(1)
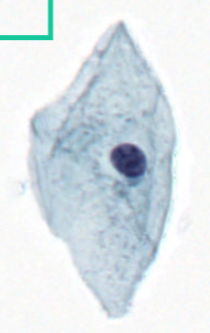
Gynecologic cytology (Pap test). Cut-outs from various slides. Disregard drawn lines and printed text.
Intermediate squamous cell(s). Category: normal cellular component.
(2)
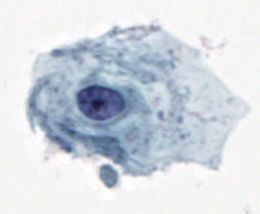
Read as intermediate squamous cell(s).
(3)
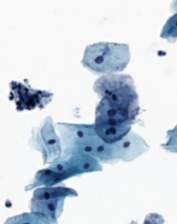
Intermediate squamous cell(s).
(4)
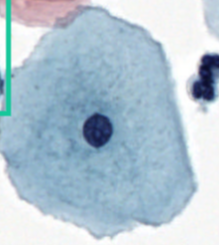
Intermediate squamous cell(s). Category: normal cellular component.
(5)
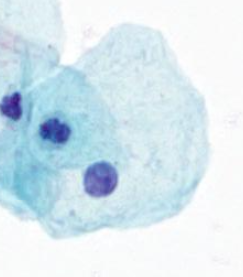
Intermediate squamous cell(s).